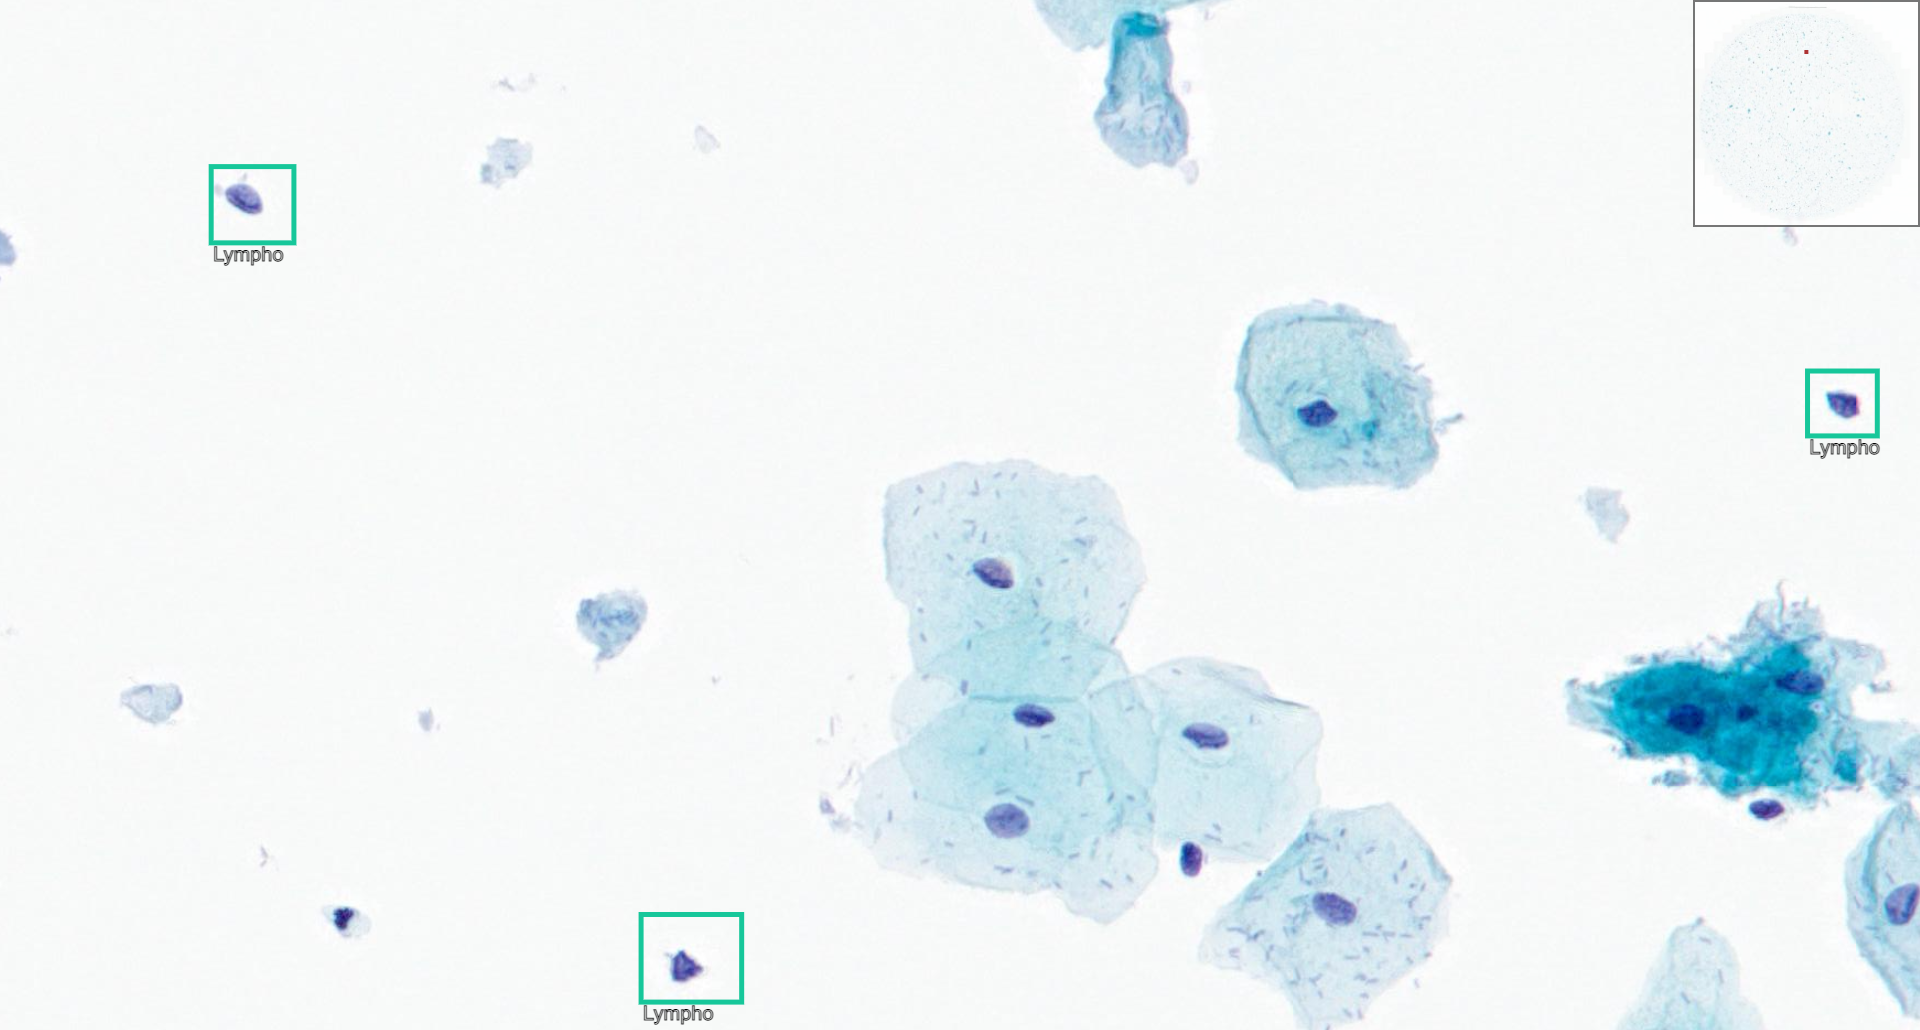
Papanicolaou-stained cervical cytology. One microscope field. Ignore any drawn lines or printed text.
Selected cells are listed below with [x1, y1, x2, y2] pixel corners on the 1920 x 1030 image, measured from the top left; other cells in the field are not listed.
Lymphocyte(s) at [211, 167, 294, 243]
Neutrophil(s) at [315, 872, 382, 962]
Intermediate squamous cell(s) at [1180, 777, 1498, 1030]
Intermediate squamous cell(s) at [1215, 277, 1475, 545]